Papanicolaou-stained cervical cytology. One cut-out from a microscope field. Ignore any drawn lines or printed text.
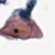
Finding: superficial squamous cell(s)
Category: normal cellular component